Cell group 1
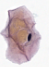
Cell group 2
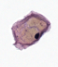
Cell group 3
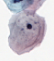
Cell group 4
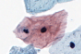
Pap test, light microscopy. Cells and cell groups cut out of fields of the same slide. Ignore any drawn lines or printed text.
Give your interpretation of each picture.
Cell group 1: superficial squamous cell(s)
Cell group 2: superficial squamous cell(s)
Cell group 3: superficial squamous cell(s)
Cell group 4: superficial squamous cell(s)